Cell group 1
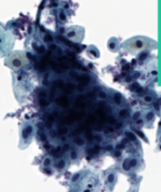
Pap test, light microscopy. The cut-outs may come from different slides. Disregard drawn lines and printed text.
Finding: atypical squamous cells, cannot exclude HSIL (ASC-H)
Category: epithelial cell abnormality, squamous
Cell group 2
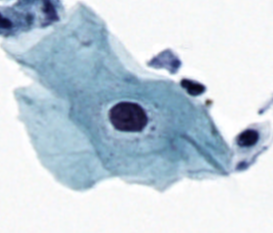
Finding: intermediate squamous cell(s)
Category: normal cellular component
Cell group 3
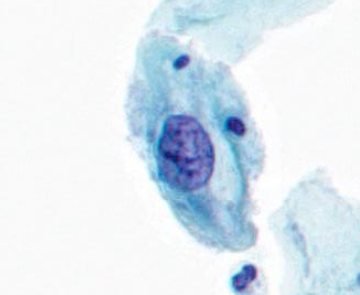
Finding: LSIL
Category: epithelial cell abnormality, squamous
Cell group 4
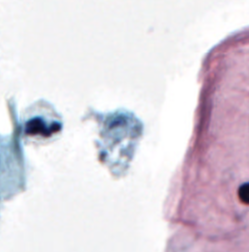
Finding: Trichomonas vaginalis
Category: organism
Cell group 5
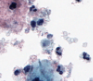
Finding: Trichomonas vaginalis
Category: organism